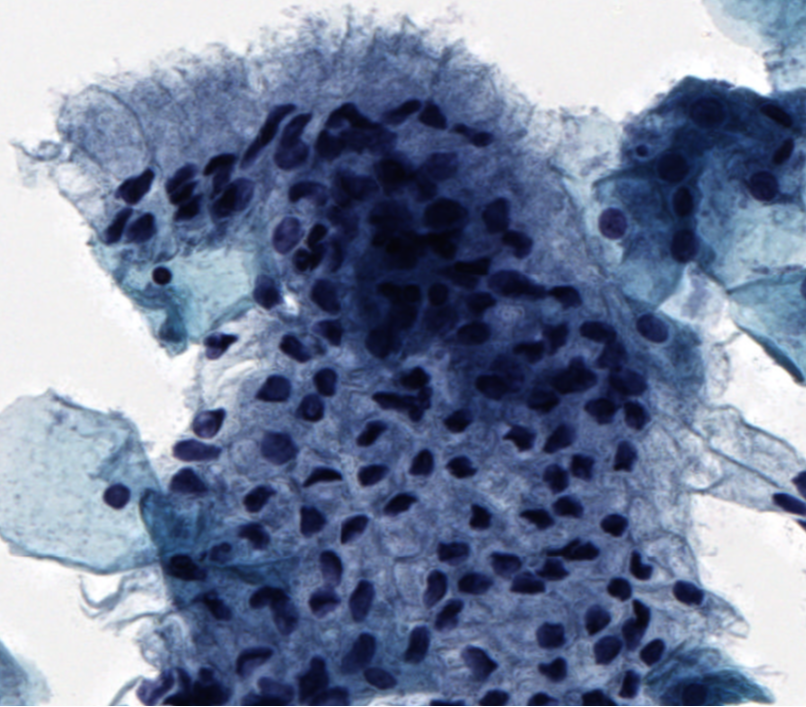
Cervical Pap test under the microscope.
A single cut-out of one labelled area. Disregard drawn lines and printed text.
Read as endocervical cell(s).